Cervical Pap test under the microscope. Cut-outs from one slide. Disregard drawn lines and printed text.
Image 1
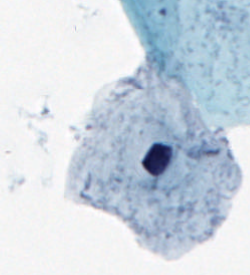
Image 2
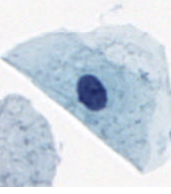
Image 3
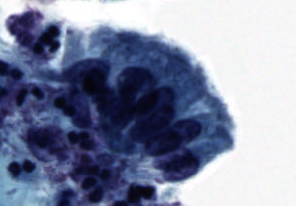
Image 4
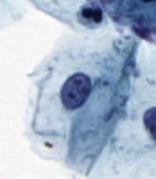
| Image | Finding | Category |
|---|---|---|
| 1 | superficial squamous cell(s) | normal cellular component |
| 2 | intermediate squamous cell(s) | normal cellular component |
| 3 | endocervical glandular cell(s) | normal cellular component |
| 4 | intermediate squamous cell(s) | normal cellular component |